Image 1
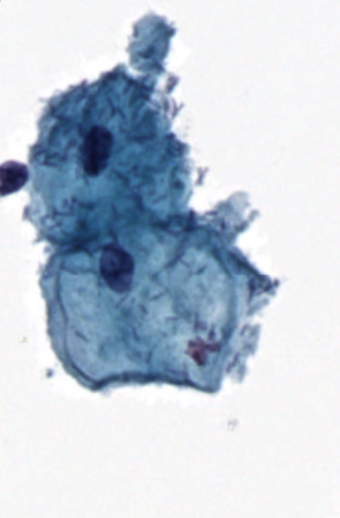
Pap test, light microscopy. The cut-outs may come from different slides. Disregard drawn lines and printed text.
{"finding": "Gardnerella vaginalis", "category": "organism"}
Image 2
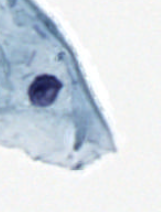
{"finding": "intermediate squamous cell(s)", "category": "normal cellular component"}
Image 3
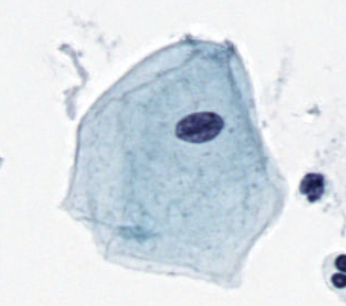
{"finding": "intermediate squamous cell(s)", "category": "normal cellular component"}
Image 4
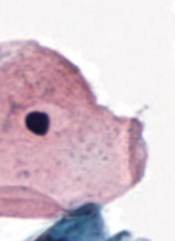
{"finding": "superficial squamous cell(s)", "category": "normal cellular component"}